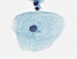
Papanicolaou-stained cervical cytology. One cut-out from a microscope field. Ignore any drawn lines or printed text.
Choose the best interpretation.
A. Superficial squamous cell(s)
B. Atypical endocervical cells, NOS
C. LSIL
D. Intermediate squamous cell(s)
D. Intermediate squamous cell(s)